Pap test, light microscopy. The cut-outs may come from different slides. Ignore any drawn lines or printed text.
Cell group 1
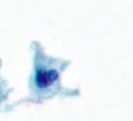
Interpretation: neutrophil(s).
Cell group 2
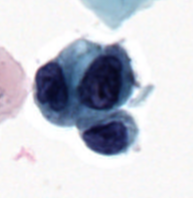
Interpretation: HSIL.